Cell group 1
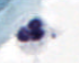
Pap test, light microscopy.
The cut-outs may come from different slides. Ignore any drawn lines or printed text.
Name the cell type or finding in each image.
The finding here is polymorphonuclear neutrophil(s).
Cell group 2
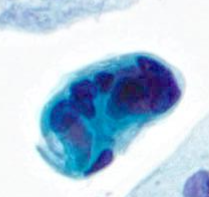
The finding here is low-grade squamous intraepithelial lesion (LSIL).
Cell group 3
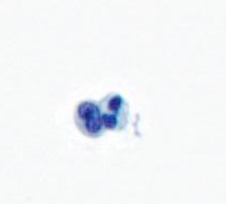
This shows polymorphonuclear neutrophil(s).
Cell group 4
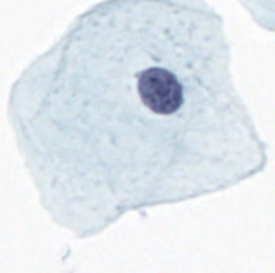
The finding here is intermediate squamous cell(s).
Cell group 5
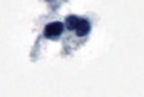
Interpretation: polymorphonuclear neutrophil(s).
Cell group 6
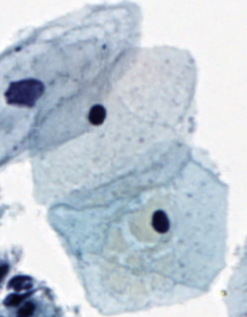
Superficial squamous cell(s). Category: normal cellular component.